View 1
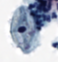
Papanicolaou-stained cervical cytology.
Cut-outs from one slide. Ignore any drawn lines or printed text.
Interpretation: intermediate squamous cell(s).
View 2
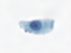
The finding here is squamous metaplasia.
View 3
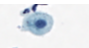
Interpretation: parabasal cell(s).
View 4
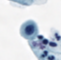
The finding here is parabasal cell(s).
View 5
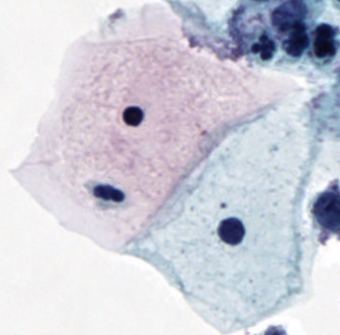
This shows superficial squamous cell(s).